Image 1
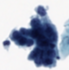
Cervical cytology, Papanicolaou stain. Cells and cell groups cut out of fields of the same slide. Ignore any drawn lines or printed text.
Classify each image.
This shows endocervical glandular cell(s).
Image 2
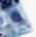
The finding here is squamous cell(s) with repair.